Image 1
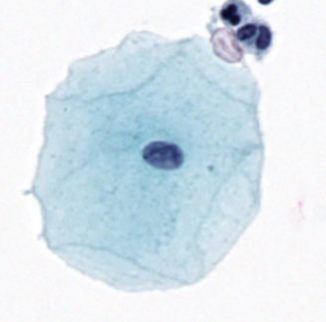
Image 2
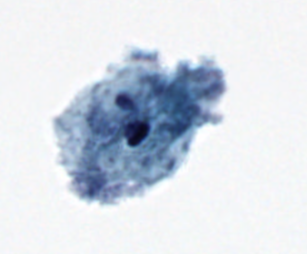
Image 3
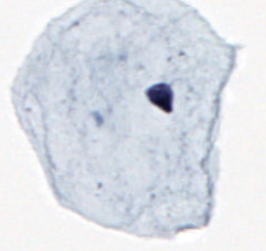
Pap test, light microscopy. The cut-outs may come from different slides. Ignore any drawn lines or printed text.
Image 1: intermediate squamous cell(s)
Image 2: Gardnerella vaginalis (shift in flora suggestive of bacterial vaginosis)
Image 3: intermediate squamous cell(s)